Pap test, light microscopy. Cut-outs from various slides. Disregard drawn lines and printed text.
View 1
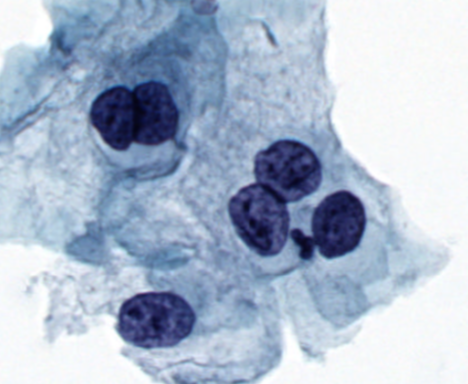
The finding here is low-grade squamous intraepithelial lesion (LSIL).
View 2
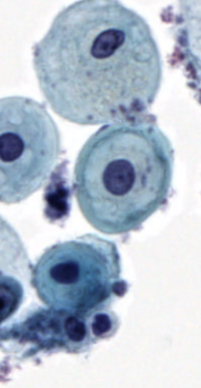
Parabasal cell(s).
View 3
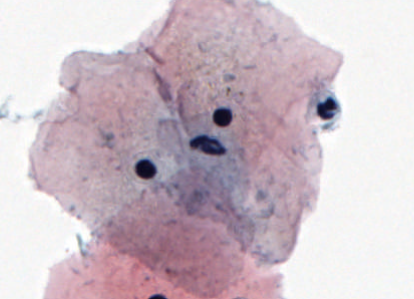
The finding here is superficial squamous cell(s).
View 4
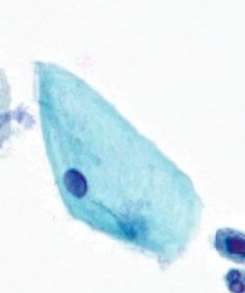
Seen here: intermediate squamous cell(s) (category: normal cellular component).
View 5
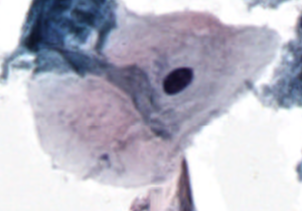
Superficial squamous cell(s).
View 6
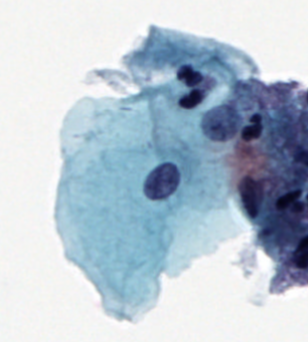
Intermediate squamous cell(s).
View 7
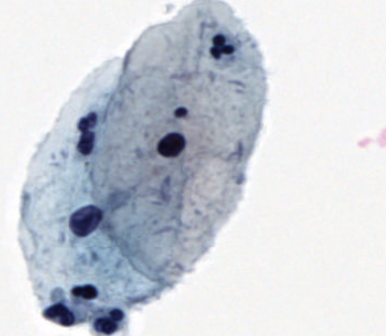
This shows intermediate squamous cell(s).
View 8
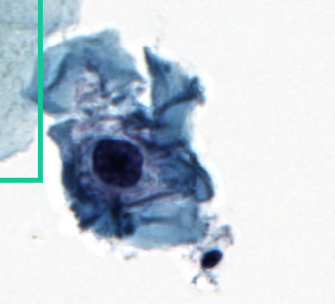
Low-grade squamous intraepithelial lesion (LSIL).